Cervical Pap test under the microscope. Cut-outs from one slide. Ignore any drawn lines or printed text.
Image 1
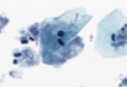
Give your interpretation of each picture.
Gardnerella vaginalis (shift in flora suggestive of bacterial vaginosis).
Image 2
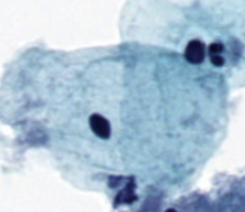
Seen here: superficial squamous cell(s) (category: normal cellular component).
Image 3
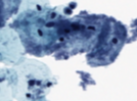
Gardnerella vaginalis (shift in flora suggestive of bacterial vaginosis).
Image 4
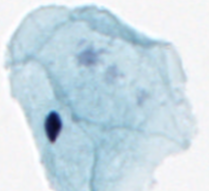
The finding here is superficial squamous cell(s).